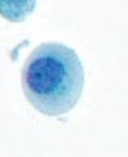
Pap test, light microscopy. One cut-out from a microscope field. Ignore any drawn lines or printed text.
Seen here: parabasal cell(s) (category: normal cellular component).